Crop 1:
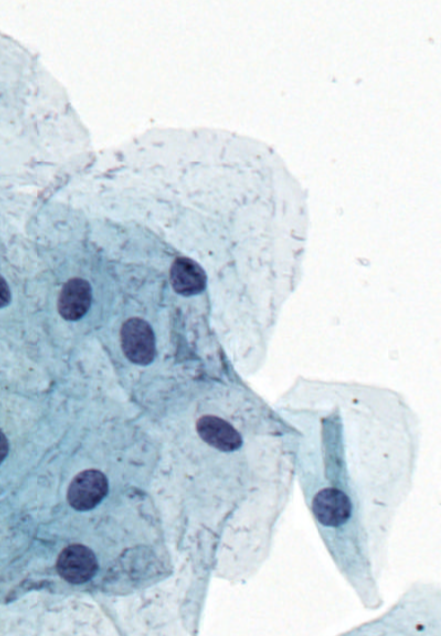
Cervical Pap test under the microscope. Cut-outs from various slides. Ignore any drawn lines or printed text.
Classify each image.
Intermediate squamous cell(s). Category: normal cellular component.
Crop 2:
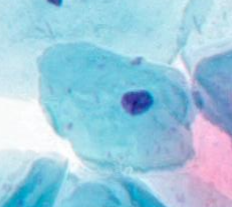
This shows intermediate squamous cell(s).
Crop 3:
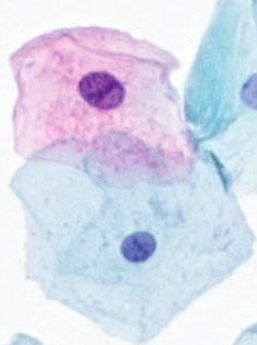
The finding here is intermediate squamous cell(s).
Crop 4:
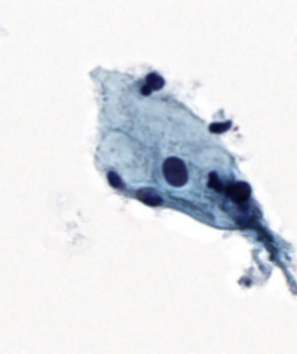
Seen here: intermediate squamous cell(s) (category: normal cellular component).
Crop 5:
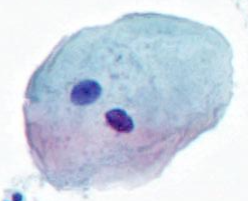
Intermediate squamous cell(s).